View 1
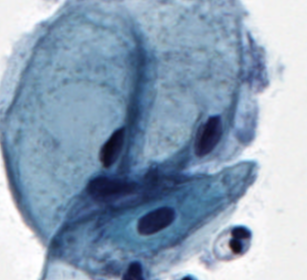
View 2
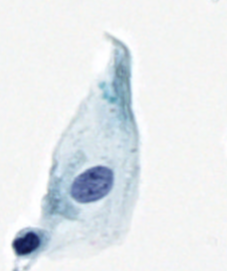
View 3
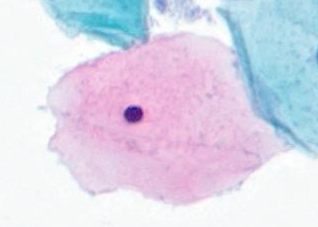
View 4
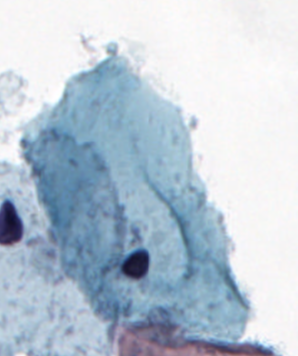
Papanicolaou-stained cervical cytology.
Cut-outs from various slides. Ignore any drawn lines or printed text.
View 1: superficial squamous cell(s)
View 2: intermediate squamous cell(s)
View 3: superficial squamous cell(s)
View 4: superficial squamous cell(s)